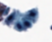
Papanicolaou-stained cervical cytology.
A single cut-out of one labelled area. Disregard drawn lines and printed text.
Seen here: squamous metaplasia (category: non-neoplastic finding).